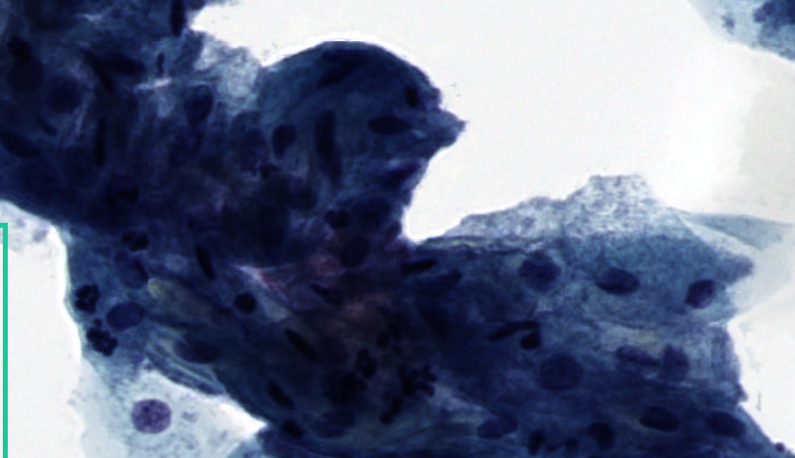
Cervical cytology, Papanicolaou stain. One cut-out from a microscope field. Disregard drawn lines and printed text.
Finding: fungal organisms morphologically consistent with Candida spp.
Category: organism